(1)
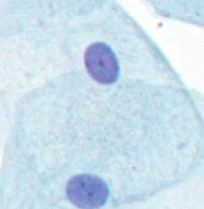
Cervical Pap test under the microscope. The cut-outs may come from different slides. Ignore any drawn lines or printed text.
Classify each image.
This shows intermediate squamous cell(s).
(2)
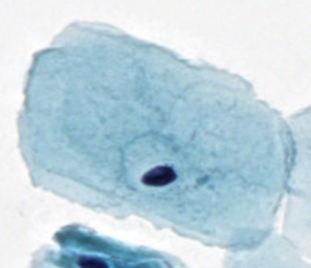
Interpretation: superficial squamous cell(s).